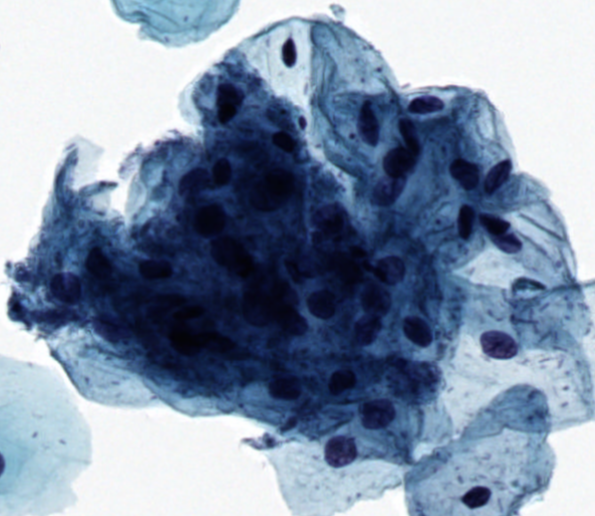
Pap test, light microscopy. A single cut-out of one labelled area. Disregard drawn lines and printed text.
Interpretation: intermediate squamous cell(s).